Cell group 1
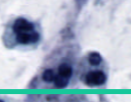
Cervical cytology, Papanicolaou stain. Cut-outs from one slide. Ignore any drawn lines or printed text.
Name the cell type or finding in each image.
The finding here is polymorphonuclear neutrophil(s).
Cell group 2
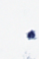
Interpretation: polymorphonuclear neutrophil(s).
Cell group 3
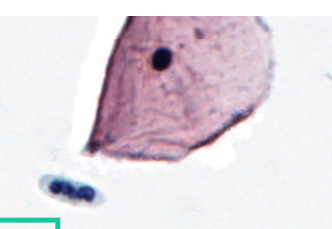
Superficial squamous cell(s).
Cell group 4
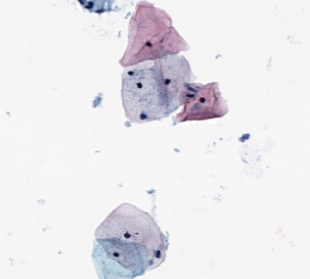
Read as superficial squamous cell(s).
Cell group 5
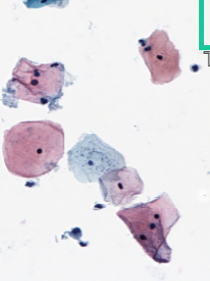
Read as superficial squamous cell(s).
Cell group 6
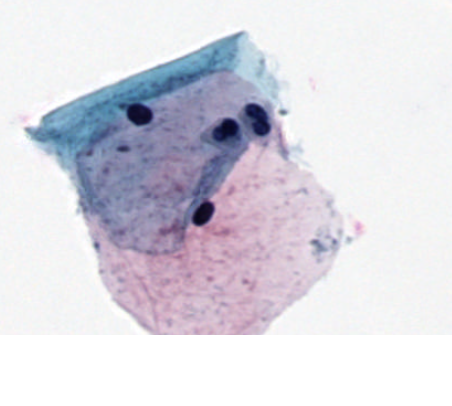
Superficial squamous cell(s). Category: normal cellular component.
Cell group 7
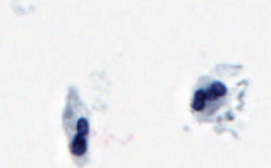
Read as polymorphonuclear neutrophil(s).
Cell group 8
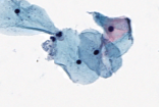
Interpretation: superficial squamous cell(s).